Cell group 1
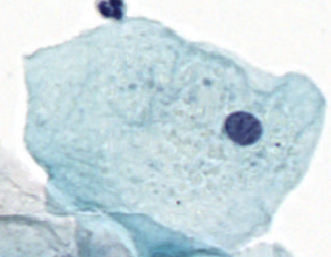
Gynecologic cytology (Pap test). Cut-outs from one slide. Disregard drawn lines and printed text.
Finding: intermediate squamous cell(s)
Category: normal cellular component
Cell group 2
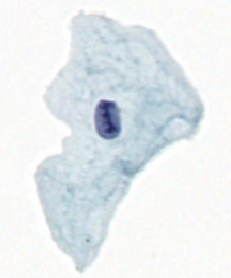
Finding: intermediate squamous cell(s)
Category: normal cellular component
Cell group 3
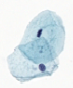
Finding: superficial squamous cell(s)
Category: normal cellular component
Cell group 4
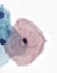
Finding: superficial squamous cell(s)
Category: normal cellular component
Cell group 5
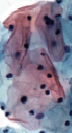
Finding: superficial squamous cell(s)
Category: normal cellular component